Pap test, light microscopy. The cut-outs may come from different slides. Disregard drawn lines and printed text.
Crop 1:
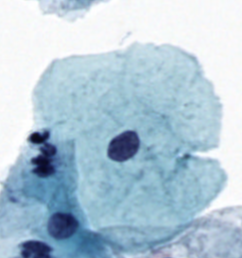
Read as intermediate squamous cell(s).
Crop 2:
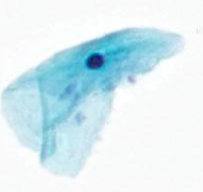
Intermediate squamous cell(s). Category: normal cellular component.